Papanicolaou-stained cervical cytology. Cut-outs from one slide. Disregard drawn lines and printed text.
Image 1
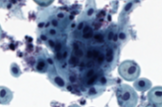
Seen here: atypical squamous cells, cannot exclude HSIL (ASC-H) (category: epithelial cell abnormality, squamous).
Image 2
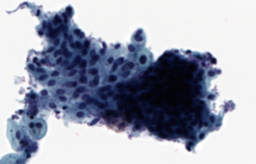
Interpretation: atypical squamous cells, cannot exclude HSIL (ASC-H).
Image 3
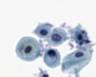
Parabasal cell(s). Category: normal cellular component.
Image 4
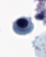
Interpretation: high-grade squamous intraepithelial lesion (HSIL).
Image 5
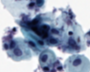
Read as atypical squamous cells, cannot exclude HSIL (ASC-H).
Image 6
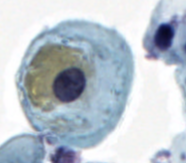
Interpretation: parabasal cell(s).